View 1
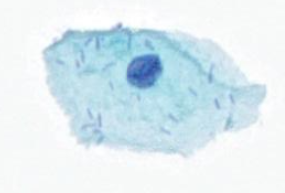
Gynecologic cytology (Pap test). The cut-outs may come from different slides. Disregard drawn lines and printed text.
Interpretation: intermediate squamous cell(s).
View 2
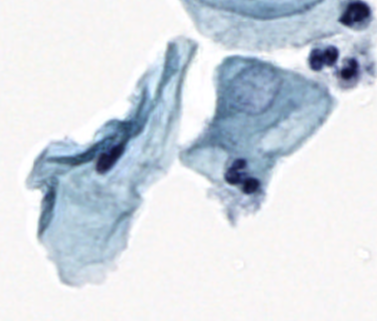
The finding here is superficial squamous cell(s).
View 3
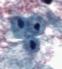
Read as squamous metaplasia.
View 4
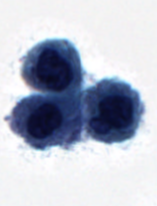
Interpretation: squamous metaplasia.
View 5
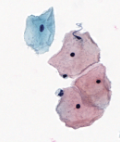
Superficial squamous cell(s).
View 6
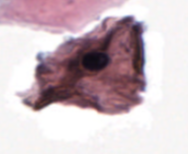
Read as superficial squamous cell(s).